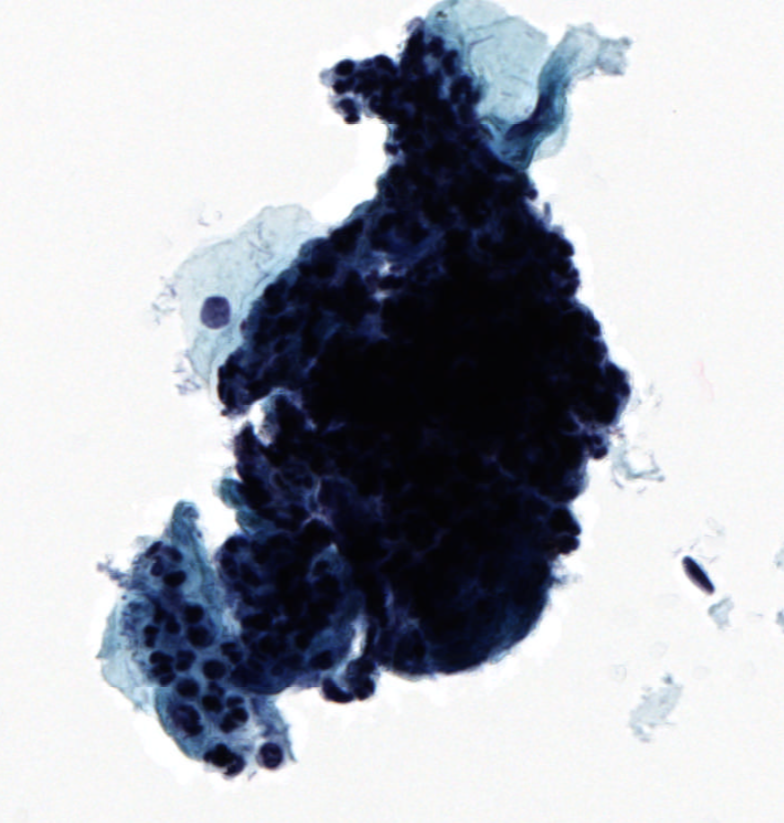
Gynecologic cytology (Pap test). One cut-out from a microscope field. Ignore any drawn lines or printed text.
Read as ASC-US.